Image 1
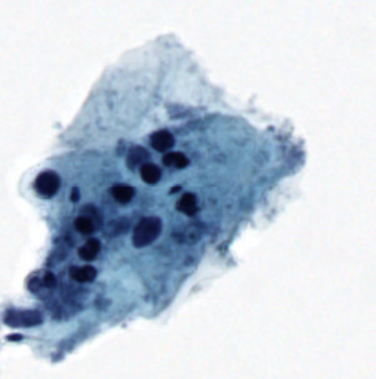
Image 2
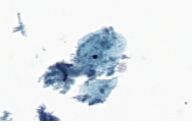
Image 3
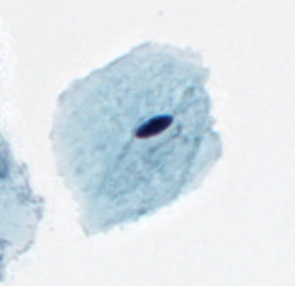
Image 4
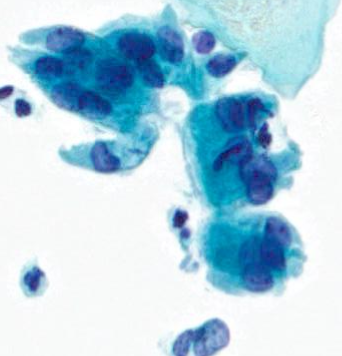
Gynecologic cytology (Pap test).
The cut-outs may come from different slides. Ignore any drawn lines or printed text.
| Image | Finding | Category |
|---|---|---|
| 1 | Gardnerella vaginalis | organism |
| 2 | Gardnerella vaginalis | organism |
| 3 | superficial squamous cell(s) | normal cellular component |
| 4 | endocervical cell(s) | normal cellular component |